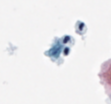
Pap test, light microscopy.
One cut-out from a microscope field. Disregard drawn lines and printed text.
Trichomonas vaginalis.